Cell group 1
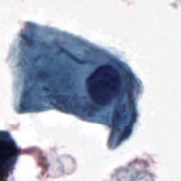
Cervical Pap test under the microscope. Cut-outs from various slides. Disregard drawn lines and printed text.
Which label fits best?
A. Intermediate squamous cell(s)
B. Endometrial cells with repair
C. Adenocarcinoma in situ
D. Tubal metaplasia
A. Intermediate squamous cell(s)
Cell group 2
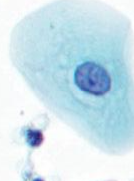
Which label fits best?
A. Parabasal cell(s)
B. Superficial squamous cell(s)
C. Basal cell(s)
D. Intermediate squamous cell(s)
D. Intermediate squamous cell(s)
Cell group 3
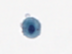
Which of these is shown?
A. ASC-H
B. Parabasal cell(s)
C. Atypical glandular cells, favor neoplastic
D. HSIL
B. Parabasal cell(s)